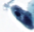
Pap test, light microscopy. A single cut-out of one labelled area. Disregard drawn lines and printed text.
Interpretation: ASC-US.